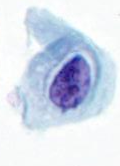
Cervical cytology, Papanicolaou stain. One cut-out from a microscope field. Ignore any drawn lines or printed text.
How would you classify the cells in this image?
Atypical squamous cells, cannot exclude HSIL (ASC-H).